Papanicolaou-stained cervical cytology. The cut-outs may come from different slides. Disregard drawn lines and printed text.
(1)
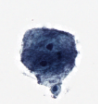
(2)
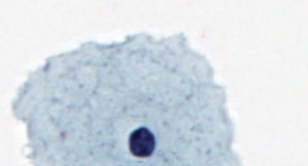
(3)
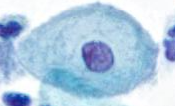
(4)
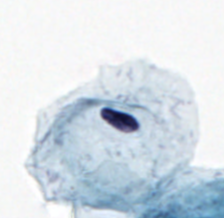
Image 1: Gardnerella vaginalis (shift in flora suggestive of bacterial vaginosis)
Image 2: intermediate squamous cell(s)
Image 3: atypical squamous cells of undetermined significance (ASC-US)
Image 4: intermediate squamous cell(s)